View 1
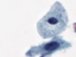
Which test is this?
Cervical Pap test under the microscope.
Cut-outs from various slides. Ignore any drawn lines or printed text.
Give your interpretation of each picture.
Seen here: LSIL (category: epithelial cell abnormality, squamous).
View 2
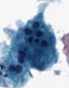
Read as squamous metaplasia.
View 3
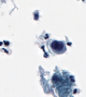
This shows atypical glandular cells, favor neoplastic (AGC-FN).